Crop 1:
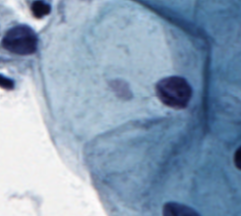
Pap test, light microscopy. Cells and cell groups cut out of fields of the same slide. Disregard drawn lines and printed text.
Seen here: intermediate squamous cell(s) (category: normal cellular component).
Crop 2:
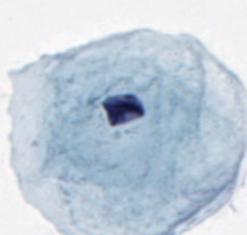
Interpretation: superficial squamous cell(s).
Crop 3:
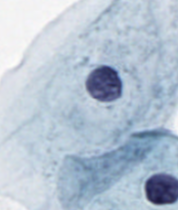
Intermediate squamous cell(s).